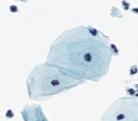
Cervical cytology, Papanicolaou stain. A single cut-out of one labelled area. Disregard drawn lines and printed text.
Intermediate squamous cell(s).